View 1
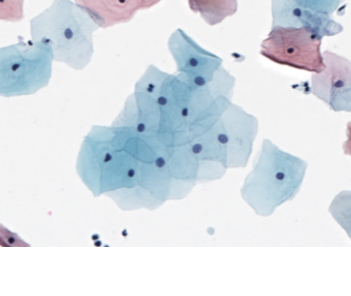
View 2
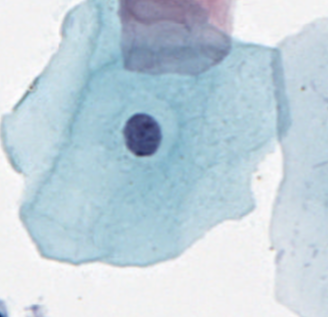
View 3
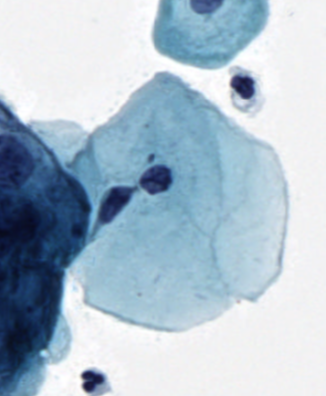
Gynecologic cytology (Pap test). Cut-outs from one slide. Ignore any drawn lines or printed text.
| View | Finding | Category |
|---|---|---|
| 1 | intermediate squamous cell(s) | normal cellular component |
| 2 | intermediate squamous cell(s) | normal cellular component |
| 3 | intermediate squamous cell(s) | normal cellular component |